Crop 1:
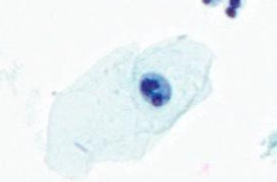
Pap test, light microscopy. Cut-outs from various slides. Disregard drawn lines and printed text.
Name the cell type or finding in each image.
Interpretation: intermediate squamous cell(s).
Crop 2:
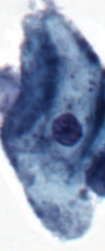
Intermediate squamous cell(s). Category: normal cellular component.
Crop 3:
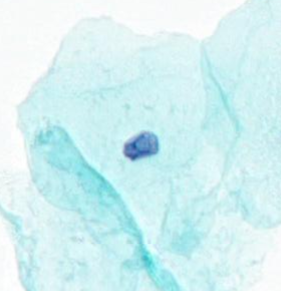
Seen here: intermediate squamous cell(s) (category: normal cellular component).
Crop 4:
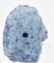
Read as Gardnerella vaginalis.
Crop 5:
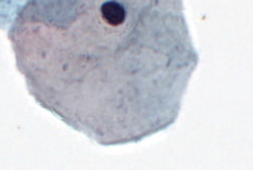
This shows superficial squamous cell(s).
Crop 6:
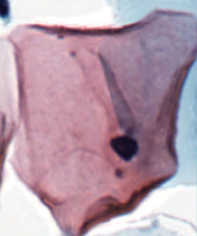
The finding here is superficial squamous cell(s).